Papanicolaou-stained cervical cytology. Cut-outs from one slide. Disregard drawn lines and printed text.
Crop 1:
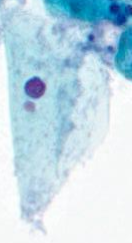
Superficial squamous cell(s).
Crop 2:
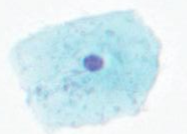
Read as superficial squamous cell(s).
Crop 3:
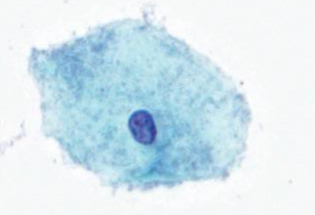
Intermediate squamous cell(s).
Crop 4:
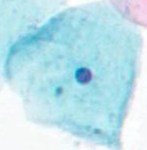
Intermediate squamous cell(s).
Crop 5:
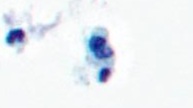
The finding here is neutrophil(s).
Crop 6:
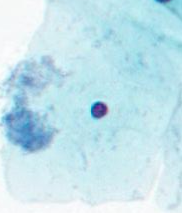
Read as superficial squamous cell(s).